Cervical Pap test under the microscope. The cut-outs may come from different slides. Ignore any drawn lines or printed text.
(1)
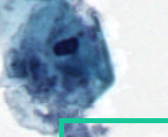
{"finding": "superficial squamous cell(s)", "category": "normal cellular component"}
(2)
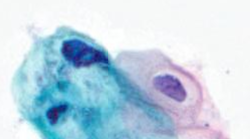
{"finding": "LSIL", "category": "epithelial cell abnormality, squamous"}